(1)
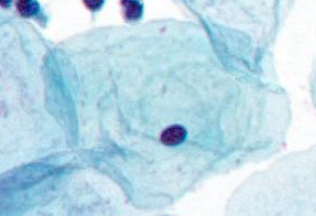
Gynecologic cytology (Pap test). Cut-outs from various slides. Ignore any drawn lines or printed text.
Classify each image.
The finding here is superficial squamous cell(s).
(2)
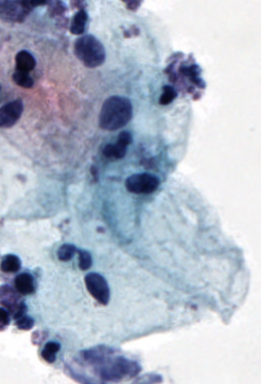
The finding here is intermediate squamous cell(s).